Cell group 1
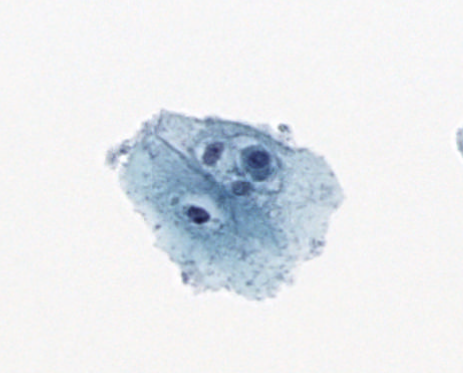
Cervical cytology, Papanicolaou stain.
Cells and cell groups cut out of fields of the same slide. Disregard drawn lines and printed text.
{"finding": "squamous cell(s) with a perinuclear halo"}
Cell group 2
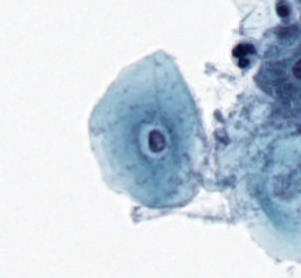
{"finding": "squamous cell(s) with a perinuclear halo"}
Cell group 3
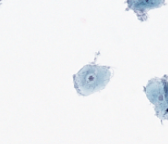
{"finding": "squamous cell(s) with a perinuclear halo"}
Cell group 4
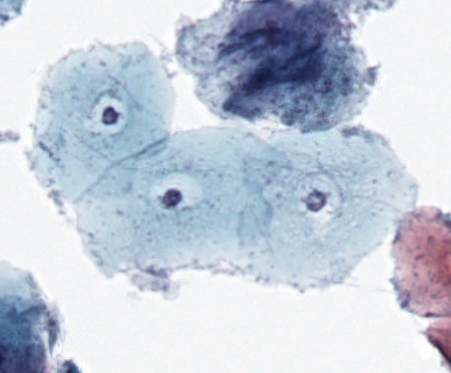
{"finding": "squamous cell(s) with a perinuclear halo"}
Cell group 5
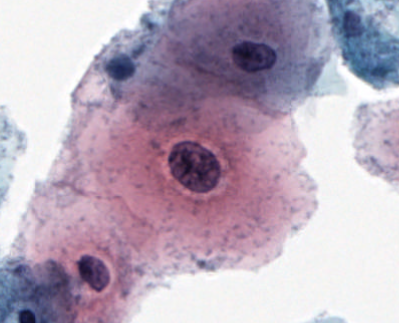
{"finding": "squamous cell(s) with a perinuclear halo"}